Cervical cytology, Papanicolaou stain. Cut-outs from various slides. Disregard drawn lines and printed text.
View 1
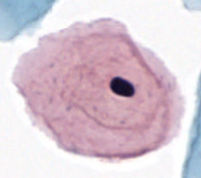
Seen here: superficial squamous cell(s) (category: normal cellular component).
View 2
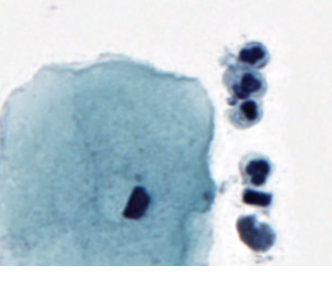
Read as superficial squamous cell(s).
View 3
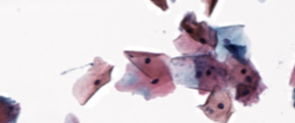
Candida spp.
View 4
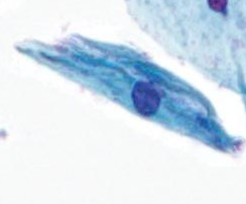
This shows intermediate squamous cell(s).